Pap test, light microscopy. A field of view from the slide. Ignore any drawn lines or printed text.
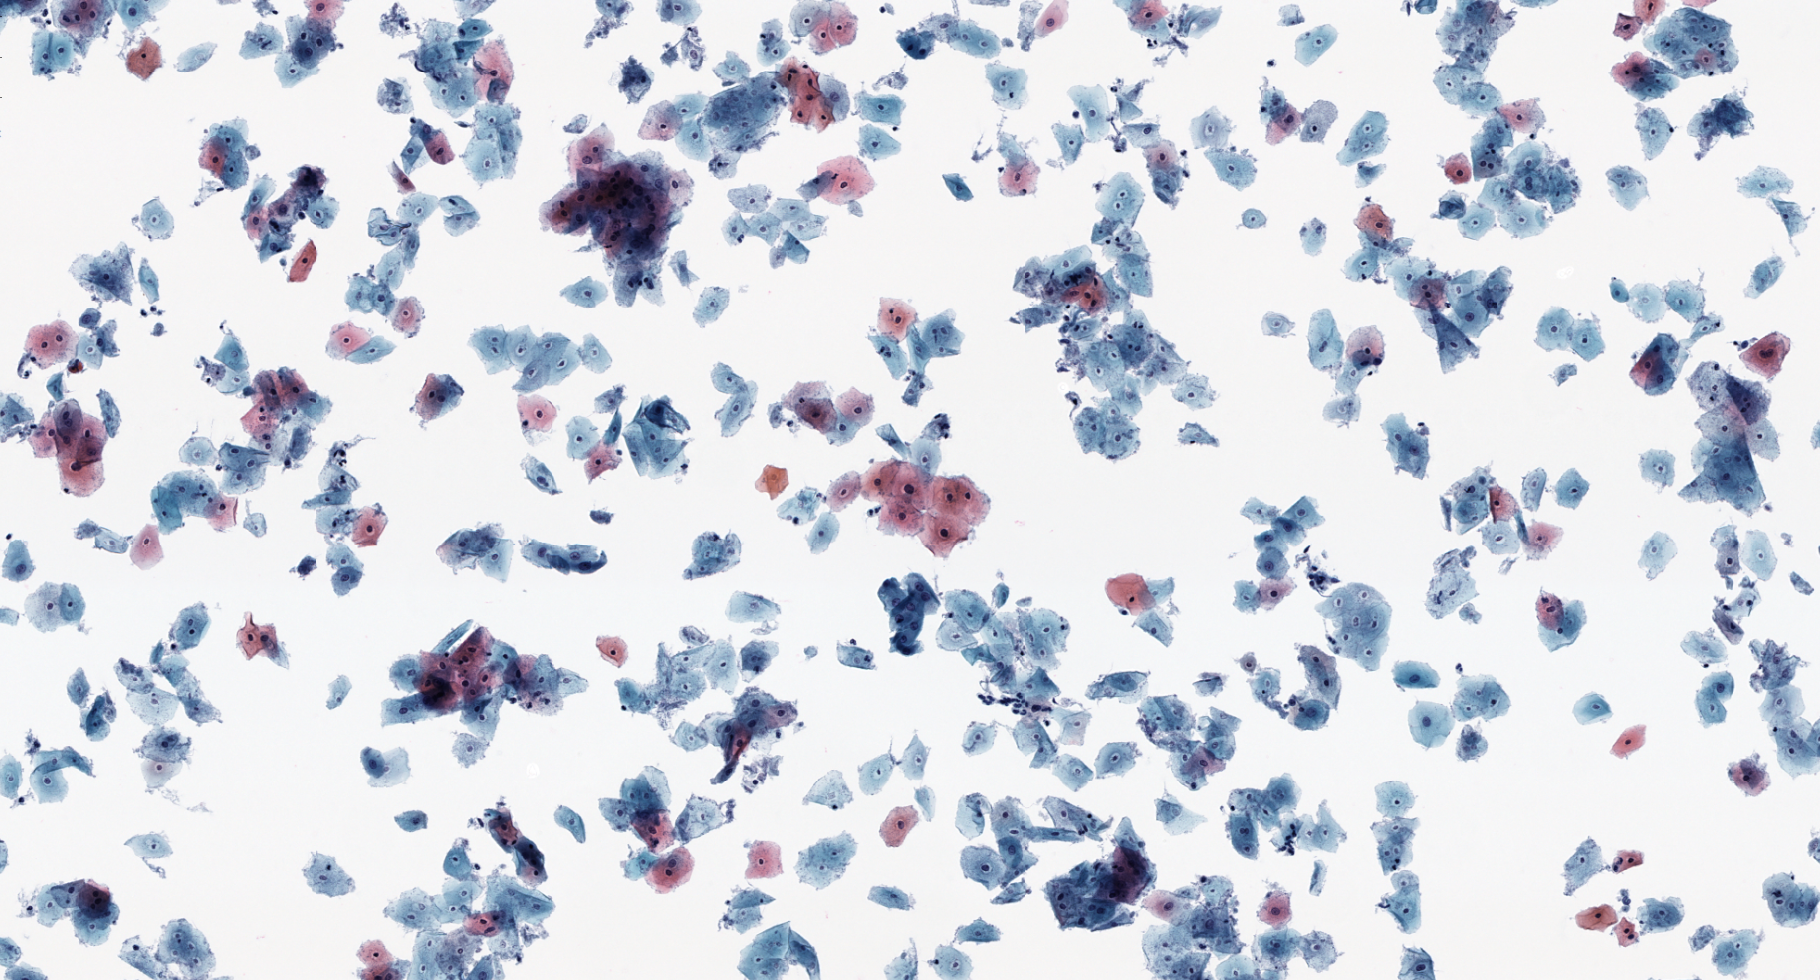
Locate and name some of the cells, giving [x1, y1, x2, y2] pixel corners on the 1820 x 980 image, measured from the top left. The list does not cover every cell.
- [460, 294, 624, 411]: squamous cell(s) with a perinuclear halo
- [877, 721, 960, 797]: squamous cell(s) with a perinuclear halo
- [1303, 565, 1419, 677]: squamous cell(s) with a perinuclear halo
- [1325, 92, 1418, 180]: squamous cell(s) with a perinuclear halo